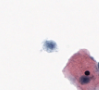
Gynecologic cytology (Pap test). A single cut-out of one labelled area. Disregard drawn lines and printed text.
Finding: Trichomonas vaginalis
Category: organism